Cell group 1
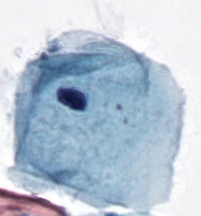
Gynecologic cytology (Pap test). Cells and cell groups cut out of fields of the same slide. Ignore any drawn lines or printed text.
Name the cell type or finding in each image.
This shows superficial squamous cell(s).
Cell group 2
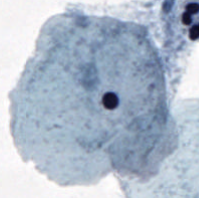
Superficial squamous cell(s). Category: normal cellular component.
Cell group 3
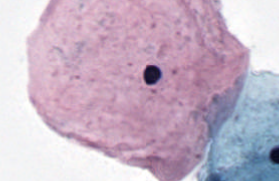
Seen here: superficial squamous cell(s) (category: normal cellular component).